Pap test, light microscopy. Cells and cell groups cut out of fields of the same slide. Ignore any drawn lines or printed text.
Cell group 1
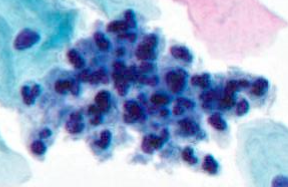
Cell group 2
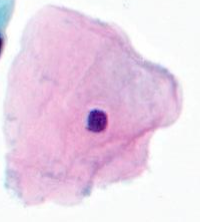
Cell group 1: neutrophil(s)
Cell group 2: superficial squamous cell(s)